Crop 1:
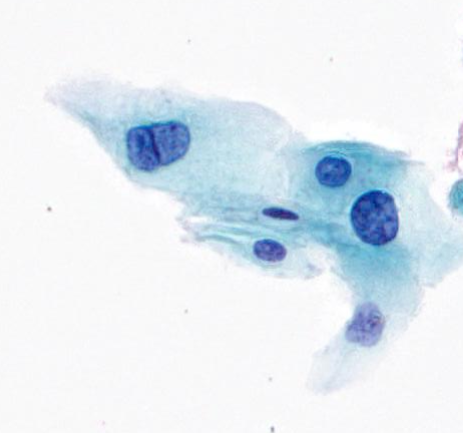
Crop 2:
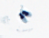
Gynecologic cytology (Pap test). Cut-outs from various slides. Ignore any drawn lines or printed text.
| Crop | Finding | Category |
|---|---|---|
| 1 | low-grade squamous intraepithelial lesion (LSIL) | epithelial cell abnormality, squamous |
| 2 | polymorphonuclear neutrophil(s) | - |